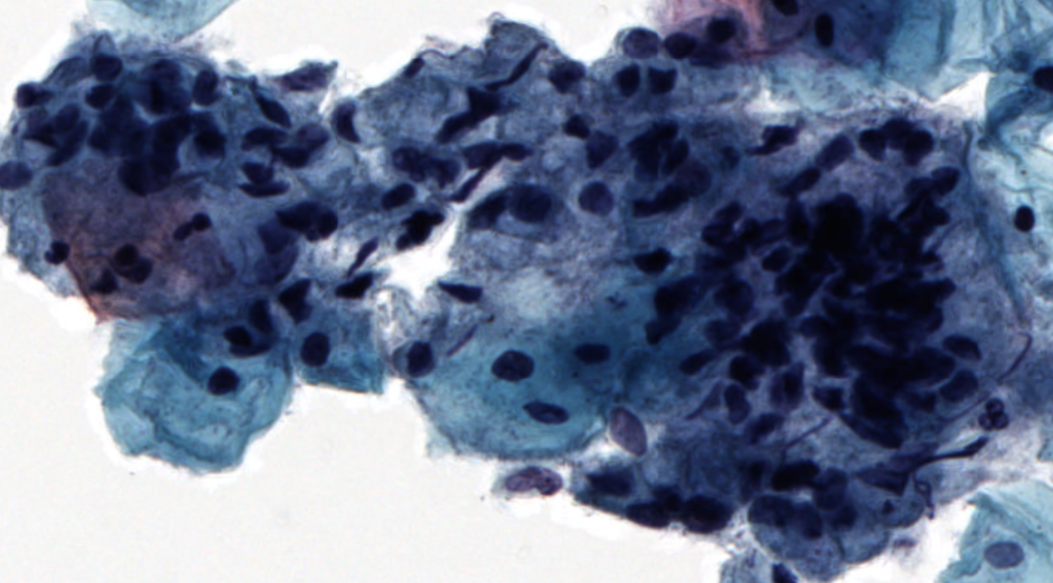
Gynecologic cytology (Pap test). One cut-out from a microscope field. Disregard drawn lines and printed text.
Endocervical glandular cell(s). Category: normal cellular component.